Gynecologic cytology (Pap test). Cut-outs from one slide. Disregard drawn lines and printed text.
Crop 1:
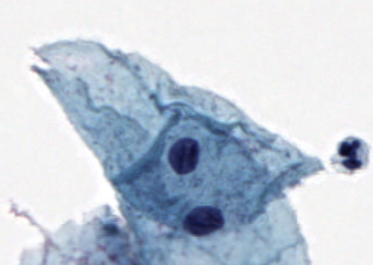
Read as intermediate squamous cell(s).
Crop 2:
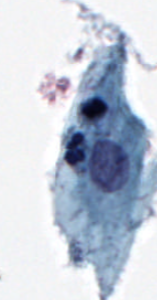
Intermediate squamous cell(s). Category: normal cellular component.
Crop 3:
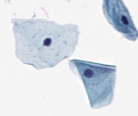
Intermediate squamous cell(s).
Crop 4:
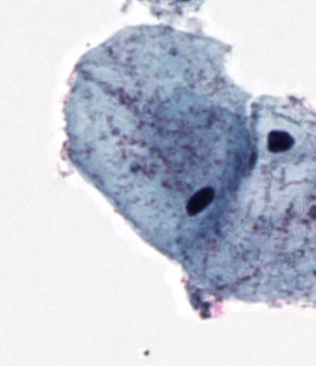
The finding here is Gardnerella vaginalis.
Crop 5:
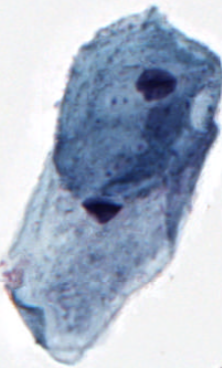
Seen here: intermediate squamous cell(s) (category: normal cellular component).